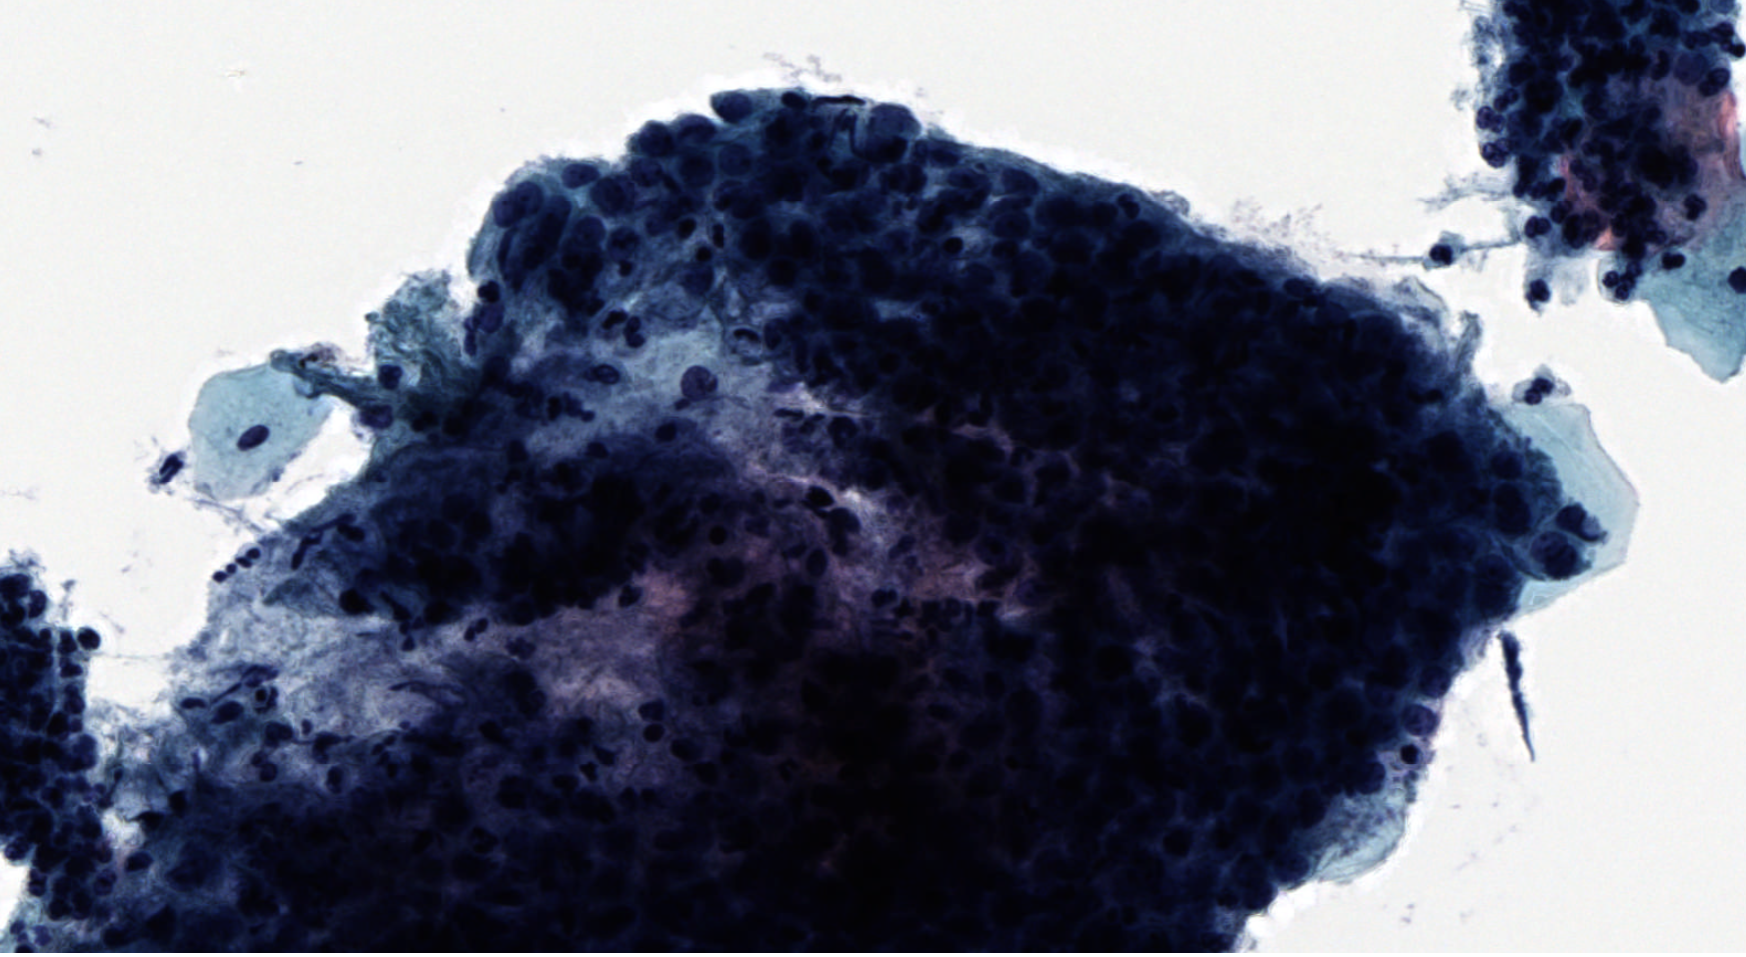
Gynecologic cytology (Pap test).
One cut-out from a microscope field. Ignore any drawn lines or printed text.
Endometrial cells.